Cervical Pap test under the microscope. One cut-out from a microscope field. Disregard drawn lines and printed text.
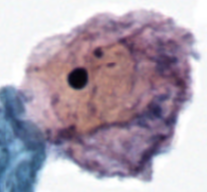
Seen here: superficial squamous cell(s) (category: normal cellular component).